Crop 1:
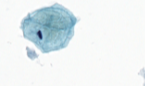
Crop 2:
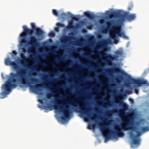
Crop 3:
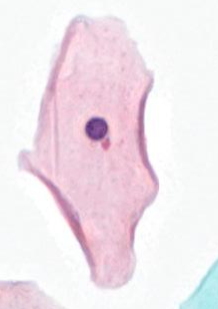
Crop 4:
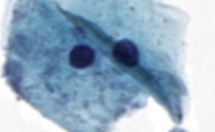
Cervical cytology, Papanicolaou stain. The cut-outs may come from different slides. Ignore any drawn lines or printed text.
{"crop_1": "superficial squamous cell(s)", "crop_2": "neutrophil(s)", "crop_3": "superficial squamous cell(s)", "crop_4": "superficial squamous cell(s)"}